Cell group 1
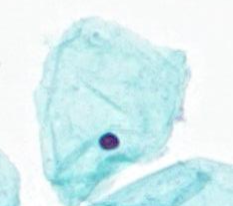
Gynecologic cytology (Pap test).
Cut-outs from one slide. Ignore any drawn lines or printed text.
{"finding": "superficial squamous cell(s)", "category": "normal cellular component"}
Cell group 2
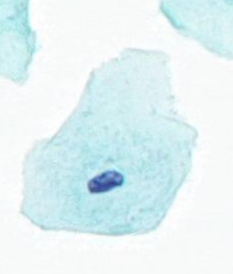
{"finding": "intermediate squamous cell(s)", "category": "normal cellular component"}